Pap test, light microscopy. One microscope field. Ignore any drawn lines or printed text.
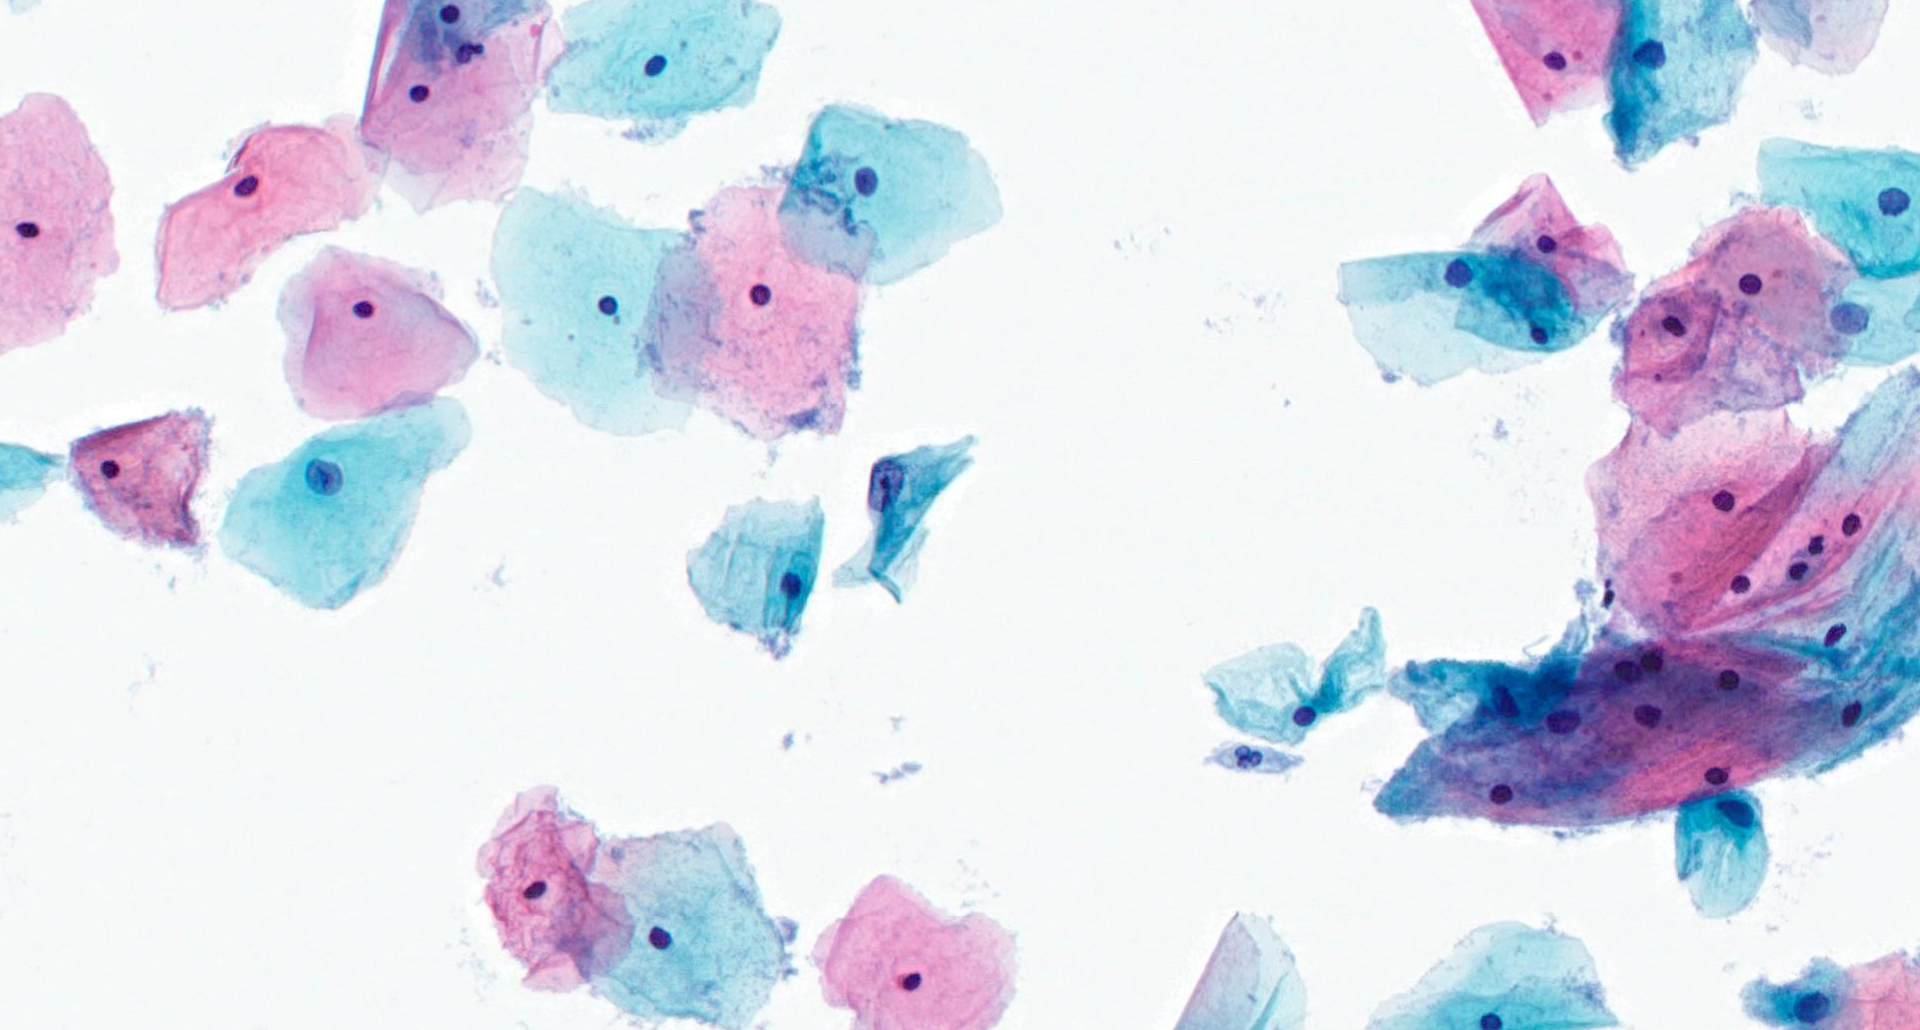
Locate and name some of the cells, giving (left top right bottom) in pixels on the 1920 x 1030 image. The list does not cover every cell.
Superficial squamous cell(s) at (56 394 216 564)
Intermediate squamous cell(s) at (196 388 483 647)
Superficial squamous cell(s) at (451 764 1051 1030)
Superficial squamous cell(s) at (668 476 850 683)
ASC-US at (828 415 1022 615)
Superficial squamous cell(s) at (1184 586 1405 816)
Intermediate squamous cell(s) at (1651 755 1798 936)